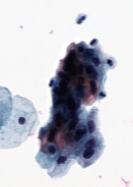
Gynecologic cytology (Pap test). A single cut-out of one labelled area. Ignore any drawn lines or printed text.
{"finding": "ASC-H", "category": "epithelial cell abnormality, squamous"}